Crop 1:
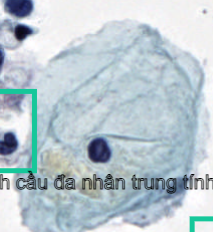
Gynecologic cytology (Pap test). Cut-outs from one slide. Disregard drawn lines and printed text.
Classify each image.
Intermediate squamous cell(s). Category: normal cellular component.
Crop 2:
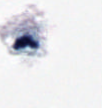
This shows neutrophil(s).
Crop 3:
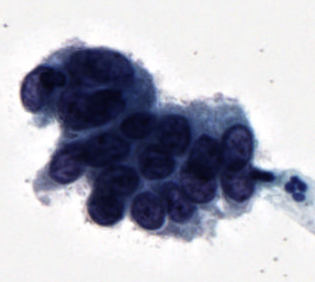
Endocervical glandular cell(s). Category: normal cellular component.
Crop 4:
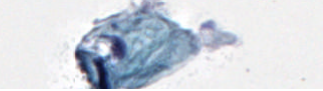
Read as intermediate squamous cell(s).
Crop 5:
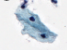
This shows intermediate squamous cell(s).
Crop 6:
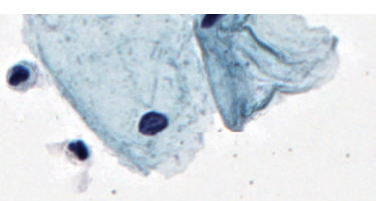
Read as intermediate squamous cell(s).
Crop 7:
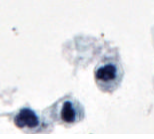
Neutrophil(s).
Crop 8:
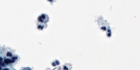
This shows neutrophil(s).